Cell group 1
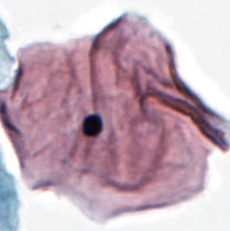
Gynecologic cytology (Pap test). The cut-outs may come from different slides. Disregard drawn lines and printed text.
Finding: superficial squamous cell(s)
Category: normal cellular component
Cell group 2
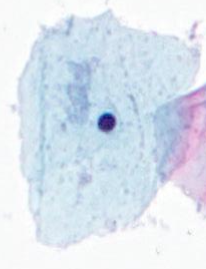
Finding: superficial squamous cell(s)
Category: normal cellular component
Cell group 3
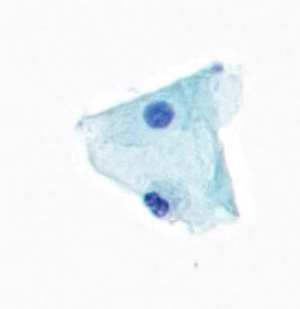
Finding: intermediate squamous cell(s)
Category: normal cellular component
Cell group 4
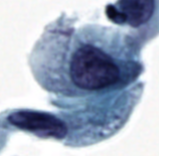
Finding: low-grade squamous intraepithelial lesion (LSIL)
Category: epithelial cell abnormality, squamous